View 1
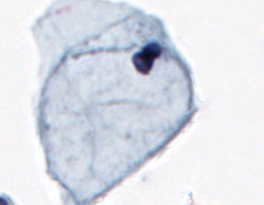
Pap test, light microscopy.
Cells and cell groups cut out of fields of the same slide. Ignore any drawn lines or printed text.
This shows superficial squamous cell(s).
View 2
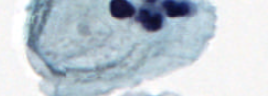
Superficial squamous cell(s). Category: normal cellular component.
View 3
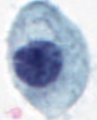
Seen here: parabasal cell(s) (category: normal cellular component).
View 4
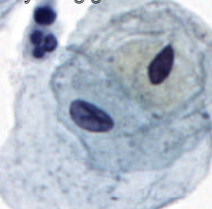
Read as intermediate squamous cell(s).
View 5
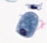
Read as histiocyte(s).
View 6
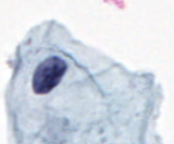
Interpretation: intermediate squamous cell(s).